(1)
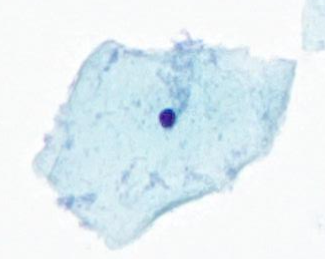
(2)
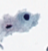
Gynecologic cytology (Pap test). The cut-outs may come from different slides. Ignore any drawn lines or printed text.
Image 1: intermediate squamous cell(s)
Image 2: intermediate squamous cell(s)